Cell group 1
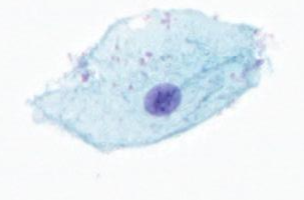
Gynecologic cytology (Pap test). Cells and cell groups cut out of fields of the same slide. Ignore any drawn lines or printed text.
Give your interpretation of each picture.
This shows intermediate squamous cell(s).
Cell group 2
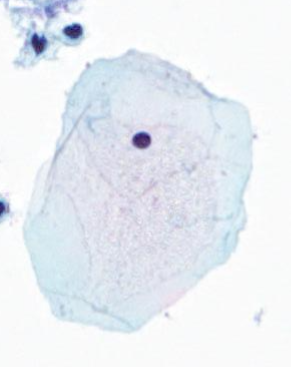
Interpretation: superficial squamous cell(s).
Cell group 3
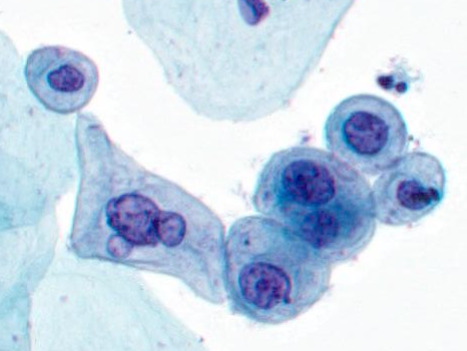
Atypical squamous cells, cannot exclude HSIL (ASC-H).
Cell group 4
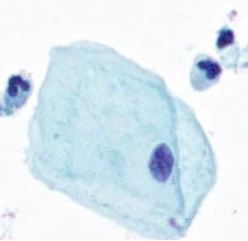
Read as intermediate squamous cell(s).
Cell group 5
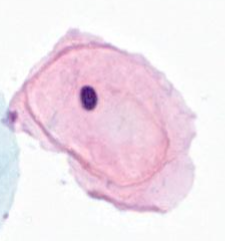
Superficial squamous cell(s).
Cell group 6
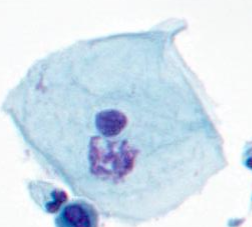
Intermediate squamous cell(s). Category: normal cellular component.